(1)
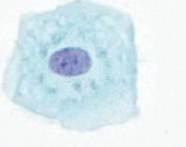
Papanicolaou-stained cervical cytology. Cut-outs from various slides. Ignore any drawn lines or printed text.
The finding here is intermediate squamous cell(s).
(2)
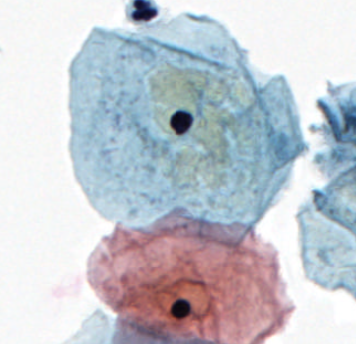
Seen here: superficial squamous cell(s) (category: normal cellular component).